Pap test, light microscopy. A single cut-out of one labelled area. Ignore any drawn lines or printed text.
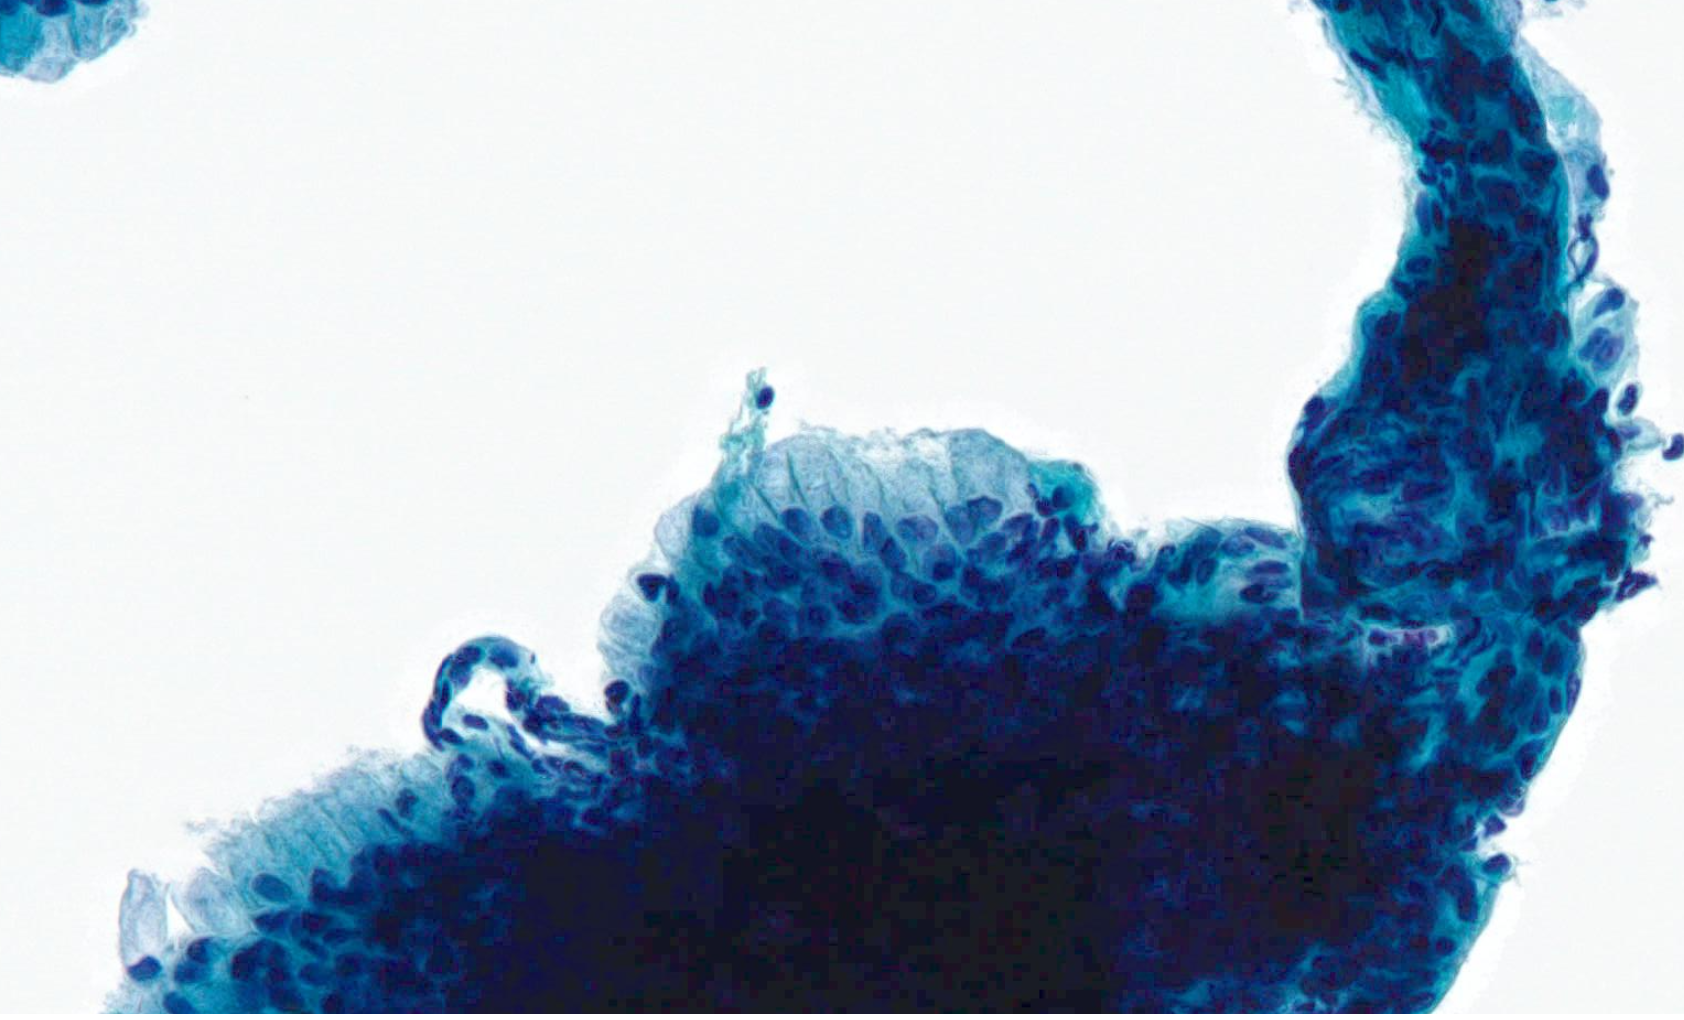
{"finding": "endocervical cell(s)", "category": "normal cellular component"}